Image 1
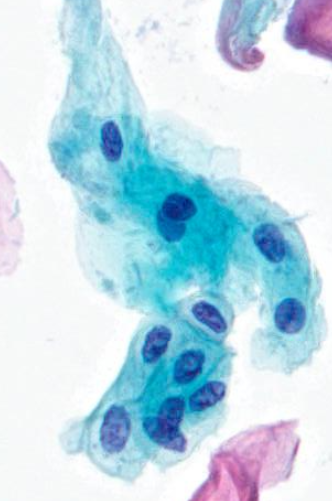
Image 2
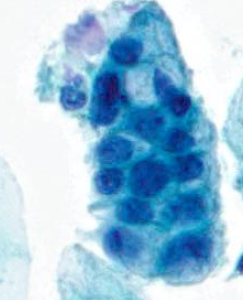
Pap test, light microscopy.
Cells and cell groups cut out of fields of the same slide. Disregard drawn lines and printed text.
{"image_1": "LSIL", "image_2": "endocervical cell(s)"}